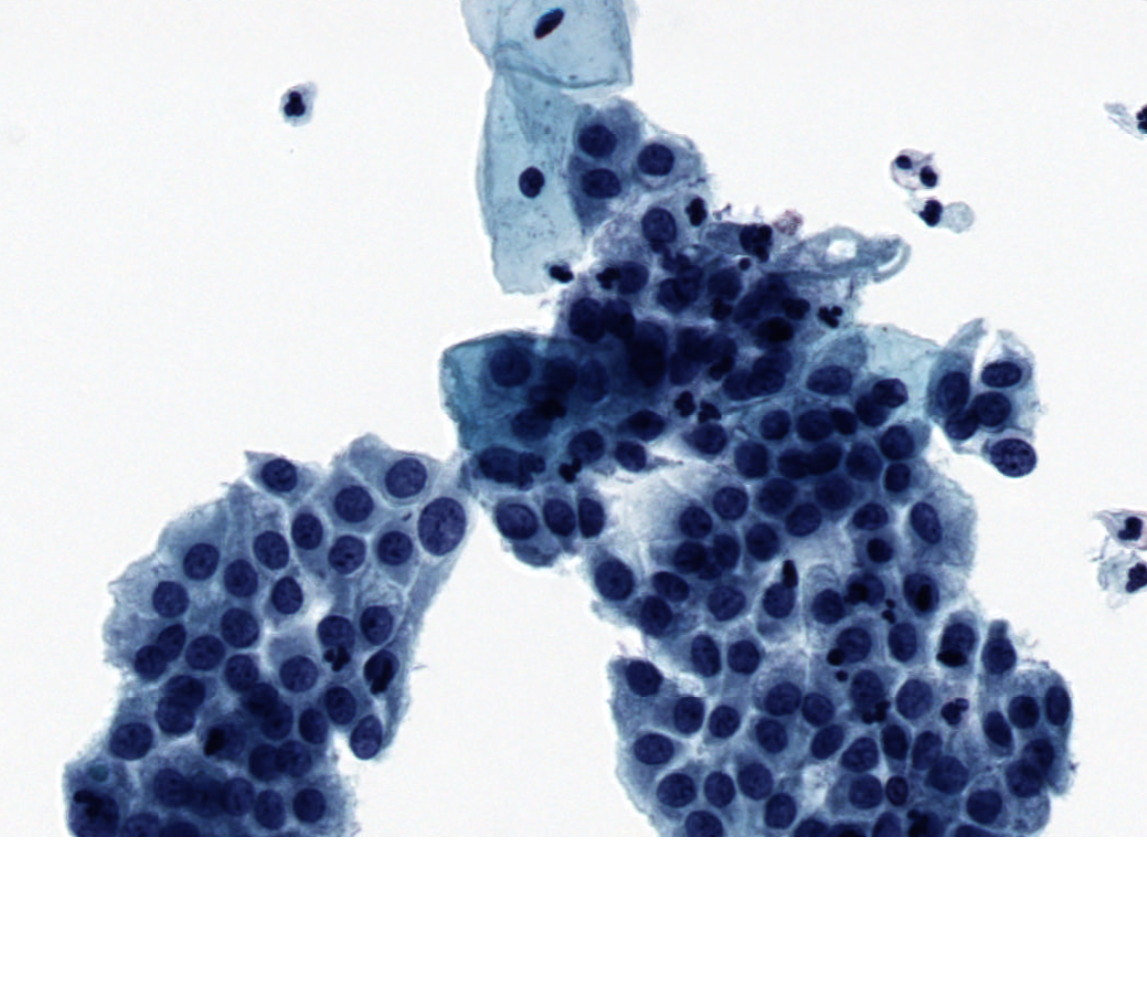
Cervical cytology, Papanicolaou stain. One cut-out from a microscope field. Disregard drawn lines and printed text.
Interpretation: endocervical cell(s).